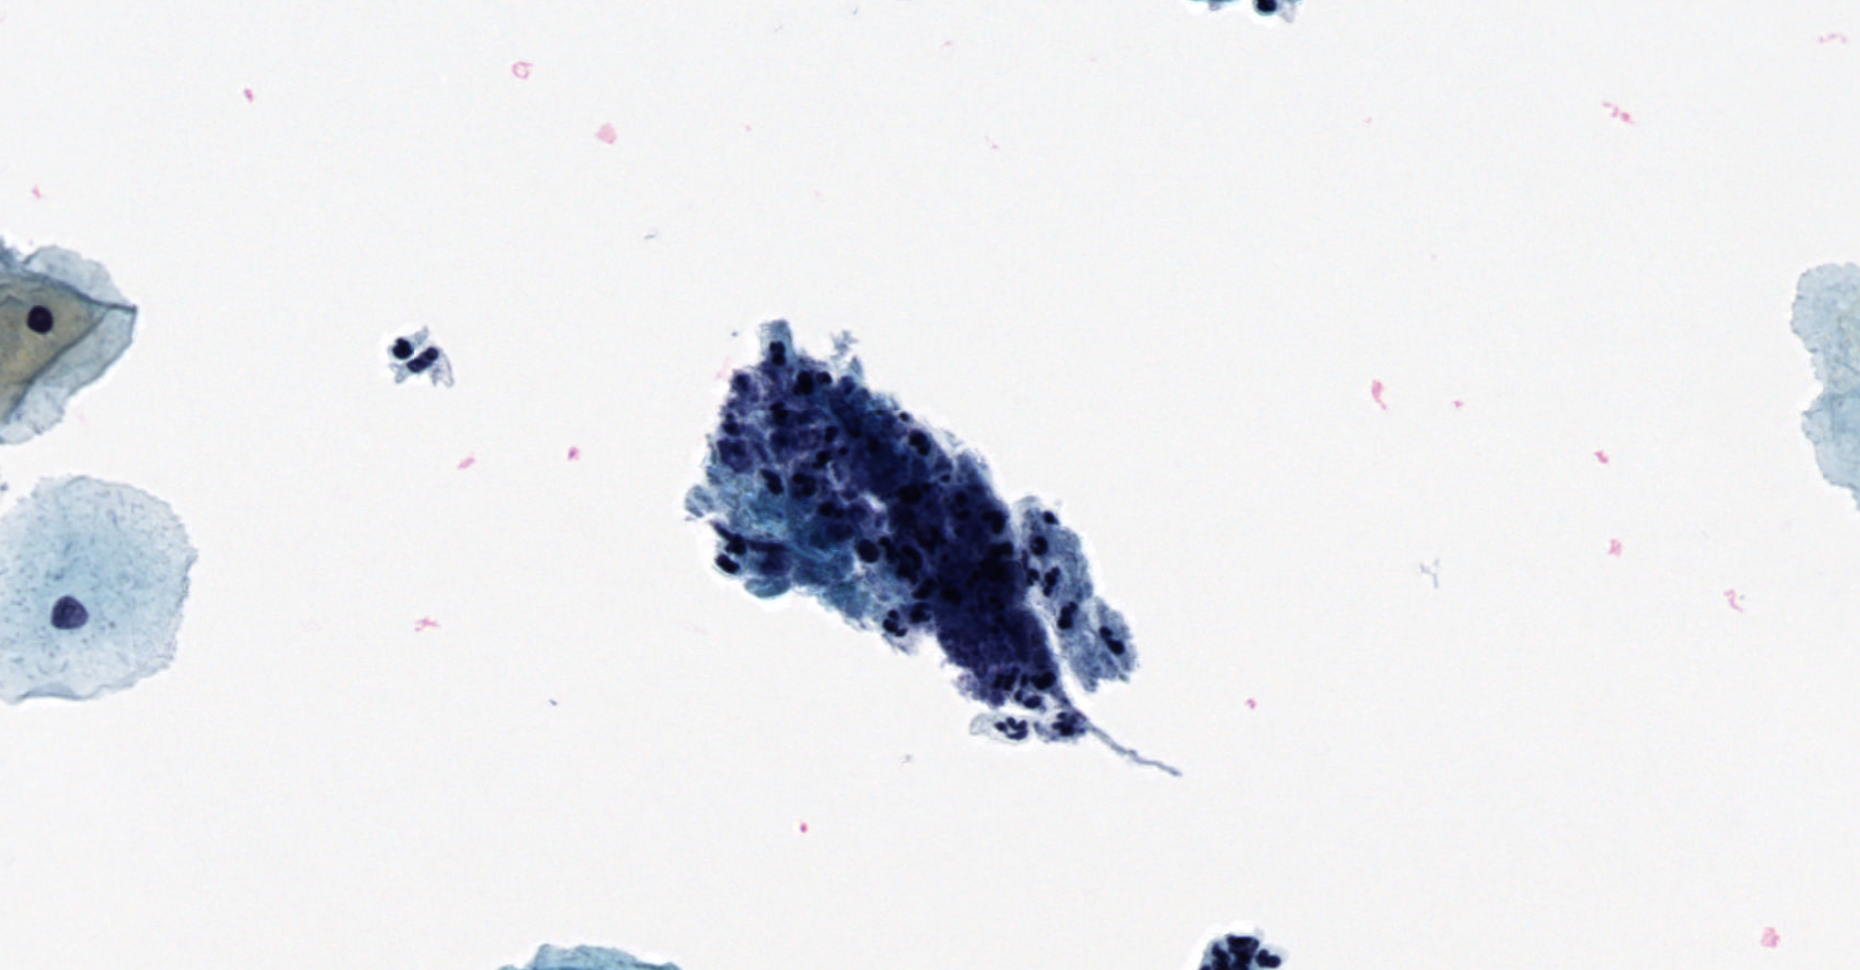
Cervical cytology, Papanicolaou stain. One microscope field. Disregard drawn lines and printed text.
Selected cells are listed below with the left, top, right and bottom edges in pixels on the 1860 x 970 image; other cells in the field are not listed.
- left=0, top=392, right=323, bottom=768: intermediate squamous cell(s)
- left=614, top=241, right=1230, bottom=783: neutrophil(s)